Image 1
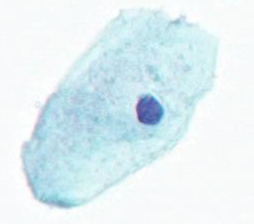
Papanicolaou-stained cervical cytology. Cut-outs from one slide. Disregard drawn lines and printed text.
Intermediate squamous cell(s).
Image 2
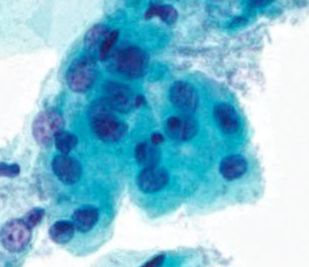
This shows squamous metaplasia.
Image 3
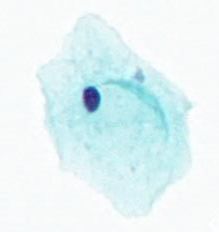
Read as superficial squamous cell(s).